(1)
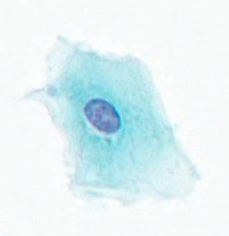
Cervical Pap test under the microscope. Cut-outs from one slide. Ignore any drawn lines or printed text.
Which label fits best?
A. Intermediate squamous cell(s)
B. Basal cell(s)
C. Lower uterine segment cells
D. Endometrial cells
A. Intermediate squamous cell(s)
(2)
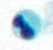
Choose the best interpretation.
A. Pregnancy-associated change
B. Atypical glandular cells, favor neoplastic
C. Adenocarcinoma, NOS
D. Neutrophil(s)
D. Neutrophil(s)